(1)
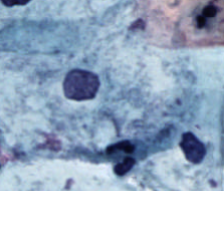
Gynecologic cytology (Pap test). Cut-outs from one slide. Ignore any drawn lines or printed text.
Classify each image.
Seen here: intermediate squamous cell(s) (category: normal cellular component).
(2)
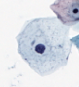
Interpretation: intermediate squamous cell(s).
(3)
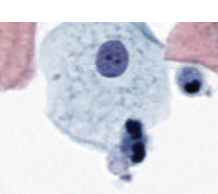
The finding here is intermediate squamous cell(s).
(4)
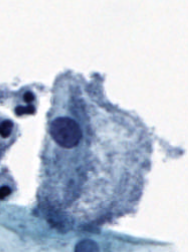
This shows Gardnerella vaginalis.
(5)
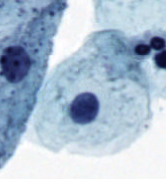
Intermediate squamous cell(s).